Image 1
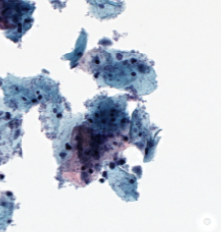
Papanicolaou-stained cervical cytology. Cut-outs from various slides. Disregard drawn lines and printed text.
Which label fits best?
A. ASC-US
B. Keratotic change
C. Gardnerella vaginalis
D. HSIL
C. Gardnerella vaginalis
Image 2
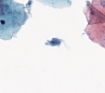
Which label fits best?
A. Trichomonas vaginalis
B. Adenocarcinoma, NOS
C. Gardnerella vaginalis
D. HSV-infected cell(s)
A. Trichomonas vaginalis